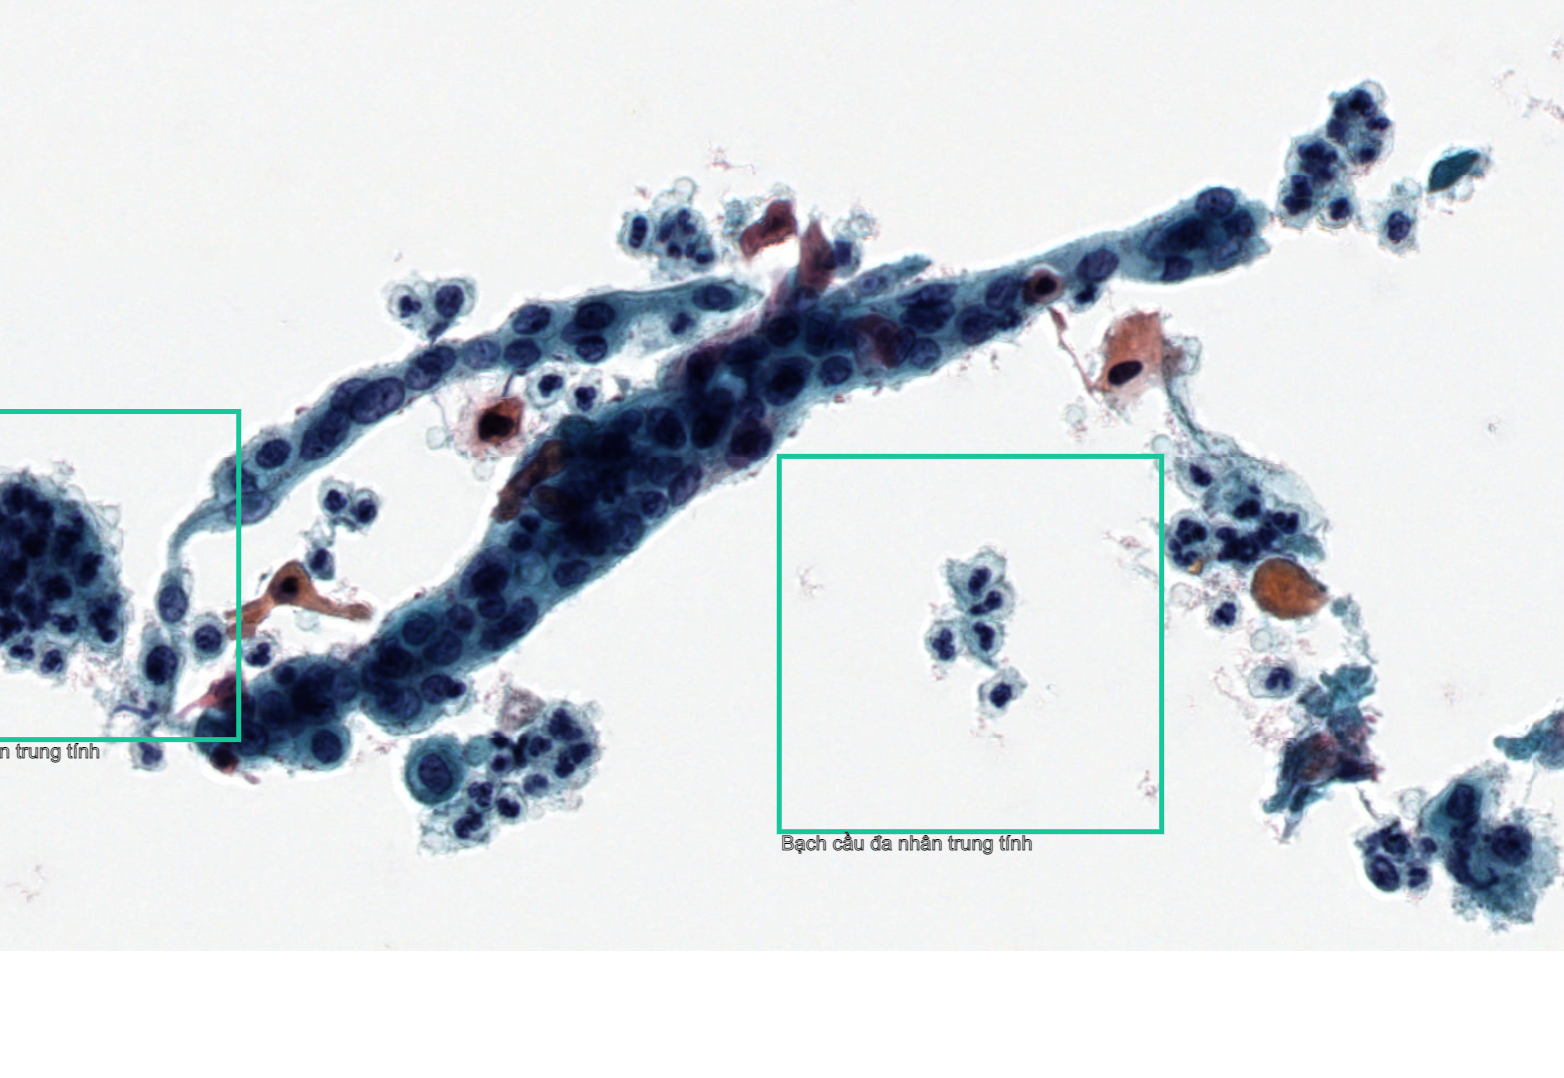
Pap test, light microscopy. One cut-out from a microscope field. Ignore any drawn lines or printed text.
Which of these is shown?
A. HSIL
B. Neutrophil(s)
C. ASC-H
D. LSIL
A. HSIL